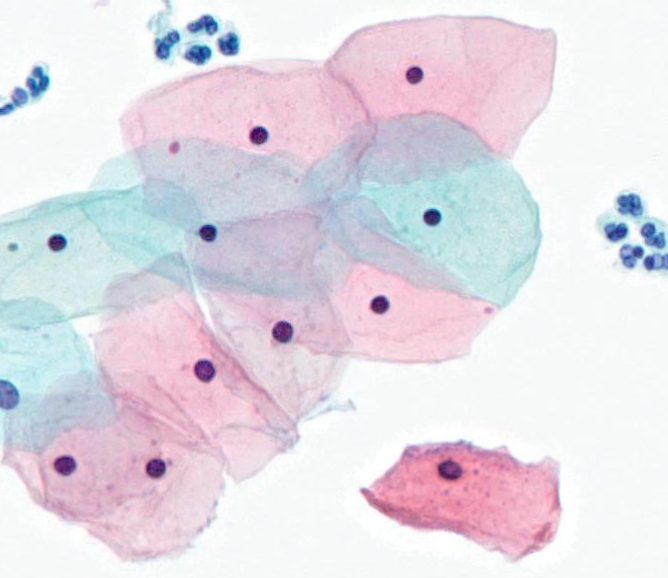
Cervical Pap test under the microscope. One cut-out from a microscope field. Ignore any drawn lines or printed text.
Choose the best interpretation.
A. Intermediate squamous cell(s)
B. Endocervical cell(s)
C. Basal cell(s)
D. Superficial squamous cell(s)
D. Superficial squamous cell(s)